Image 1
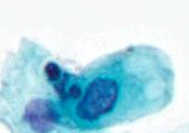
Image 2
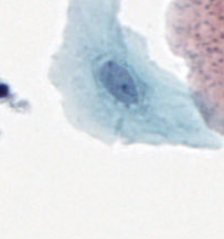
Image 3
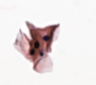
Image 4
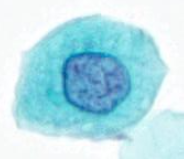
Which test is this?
Papanicolaou-stained cervical cytology.
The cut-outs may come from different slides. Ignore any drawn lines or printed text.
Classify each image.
Image 1: low-grade squamous intraepithelial lesion (LSIL)
Image 2: intermediate squamous cell(s)
Image 3: keratotic change
Image 4: ASC-H